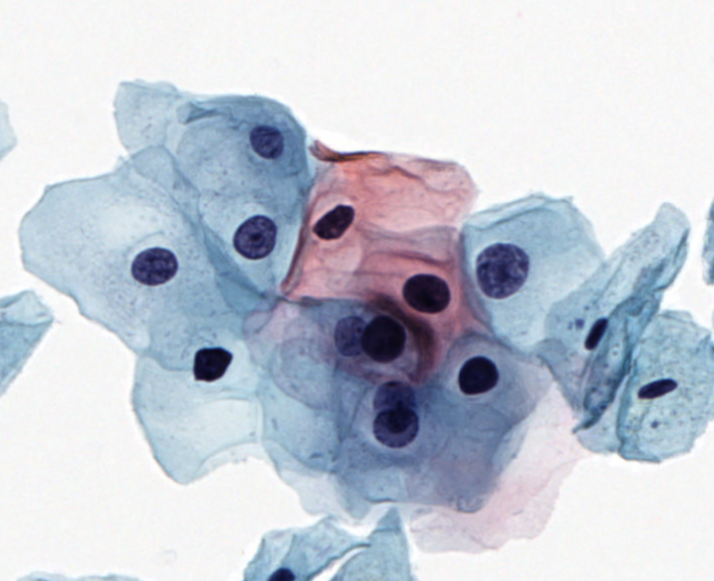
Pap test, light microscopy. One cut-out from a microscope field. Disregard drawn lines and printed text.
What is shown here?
Interpretation: ASC-US.